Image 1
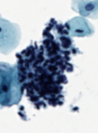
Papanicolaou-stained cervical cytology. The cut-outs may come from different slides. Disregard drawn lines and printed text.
Finding: neutrophil(s)
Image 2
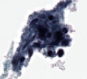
Finding: HSIL
Category: epithelial cell abnormality, squamous
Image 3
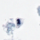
Finding: neutrophil(s)
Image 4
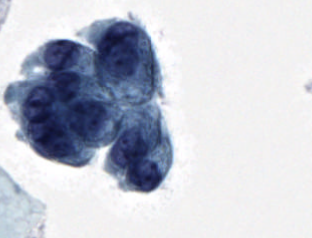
Finding: endocervical glandular cell(s)
Category: normal cellular component